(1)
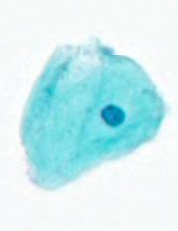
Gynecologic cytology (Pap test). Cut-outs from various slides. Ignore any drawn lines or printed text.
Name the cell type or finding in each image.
Intermediate squamous cell(s).
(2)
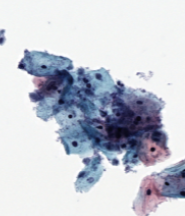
Seen here: shift in flora suggestive of bacterial vaginosis (category: organism).
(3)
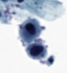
The finding here is HSIL.
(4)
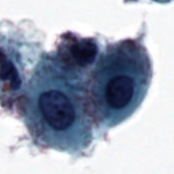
Interpretation: basal cell(s).
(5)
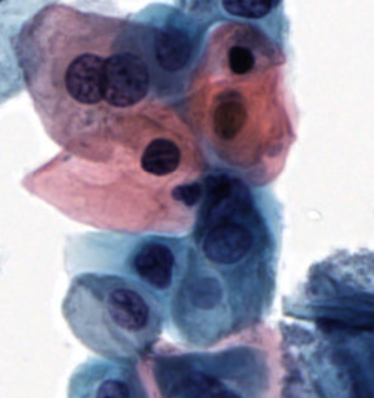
Atypical squamous cells of undetermined significance (ASC-US). Category: epithelial cell abnormality, squamous.